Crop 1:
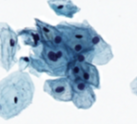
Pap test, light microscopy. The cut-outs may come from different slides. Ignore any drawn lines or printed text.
{"finding": "ASC-US", "category": "epithelial cell abnormality, squamous"}
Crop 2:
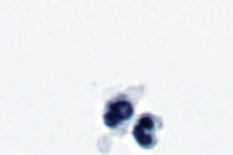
{"finding": "neutrophil(s)"}
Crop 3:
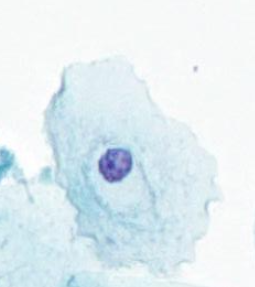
{"finding": "superficial squamous cell(s)", "category": "normal cellular component"}
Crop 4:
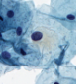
{"finding": "intermediate squamous cell(s)", "category": "normal cellular component"}
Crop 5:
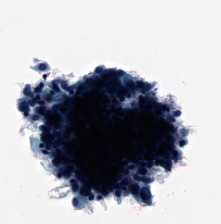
{"finding": "ASC-H", "category": "epithelial cell abnormality, squamous"}
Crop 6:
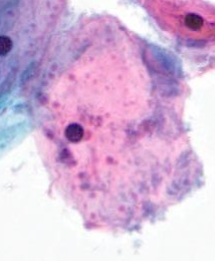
{"finding": "Gardnerella vaginalis", "category": "organism"}